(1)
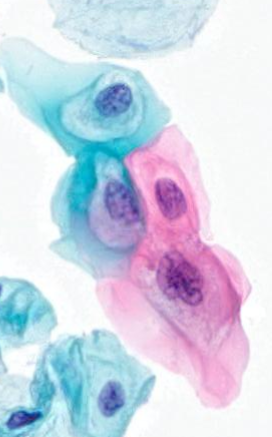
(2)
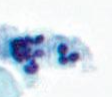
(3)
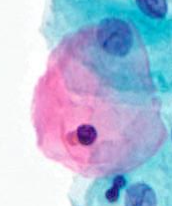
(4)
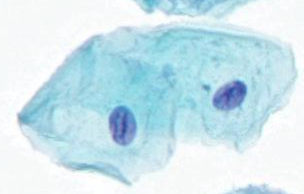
Cervical Pap test under the microscope.
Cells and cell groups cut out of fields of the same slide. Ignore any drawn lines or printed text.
Image 1: LSIL
Image 2: neutrophil(s)
Image 3: superficial squamous cell(s)
Image 4: intermediate squamous cell(s)